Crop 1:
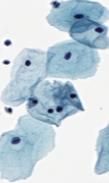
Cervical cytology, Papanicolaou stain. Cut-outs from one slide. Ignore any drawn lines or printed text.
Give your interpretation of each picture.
This shows intermediate squamous cell(s).
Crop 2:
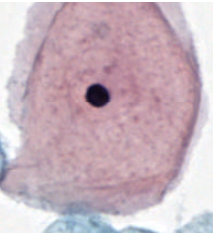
Seen here: superficial squamous cell(s) (category: normal cellular component).
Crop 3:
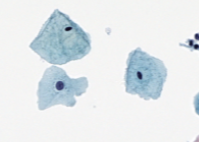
Interpretation: intermediate squamous cell(s).
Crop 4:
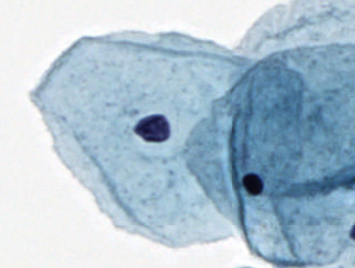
This shows intermediate squamous cell(s).